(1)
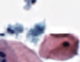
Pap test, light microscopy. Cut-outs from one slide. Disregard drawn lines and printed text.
Trichomonas vaginalis. Category: organism.
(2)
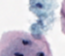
Interpretation: Trichomonas vaginalis.
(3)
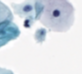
Trichomonas vaginalis.
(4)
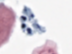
This shows Trichomonas vaginalis.
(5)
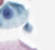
Trichomonas vaginalis.